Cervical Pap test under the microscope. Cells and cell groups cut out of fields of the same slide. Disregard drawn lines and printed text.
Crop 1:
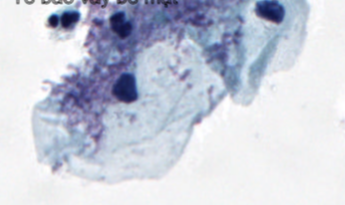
Finding: intermediate squamous cell(s)
Category: normal cellular component
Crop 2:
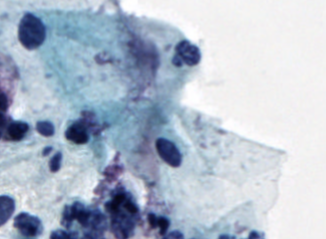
Finding: intermediate squamous cell(s)
Category: normal cellular component
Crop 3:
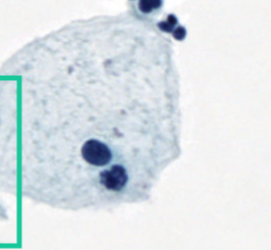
Finding: superficial squamous cell(s)
Category: normal cellular component